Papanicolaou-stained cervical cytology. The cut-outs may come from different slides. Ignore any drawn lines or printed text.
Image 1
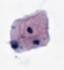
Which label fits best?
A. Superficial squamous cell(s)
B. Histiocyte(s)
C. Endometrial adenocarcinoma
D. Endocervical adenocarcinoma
A. Superficial squamous cell(s)
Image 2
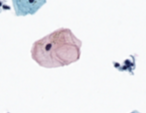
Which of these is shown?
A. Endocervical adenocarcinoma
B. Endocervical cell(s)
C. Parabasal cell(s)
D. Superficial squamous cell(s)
D. Superficial squamous cell(s)